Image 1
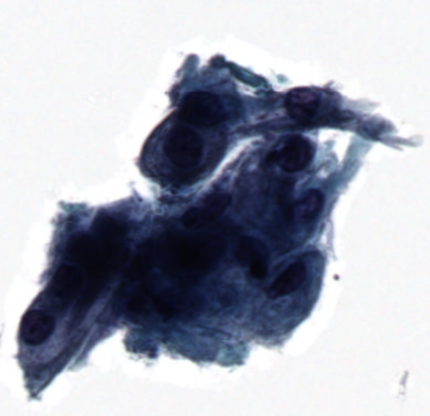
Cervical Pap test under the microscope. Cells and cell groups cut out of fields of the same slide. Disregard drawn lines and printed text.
The finding here is parabasal cell(s).
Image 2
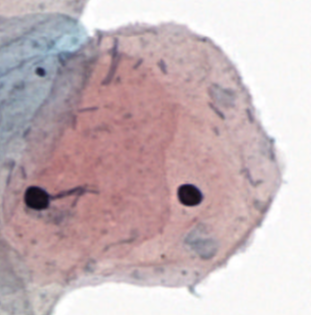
Read as superficial squamous cell(s).
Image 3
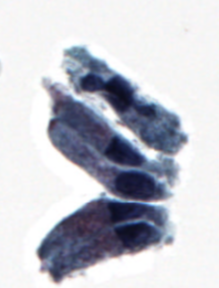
Seen here: endocervical glandular cell(s) (category: normal cellular component).
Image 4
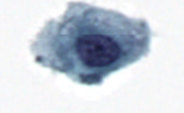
Interpretation: parabasal cell(s).
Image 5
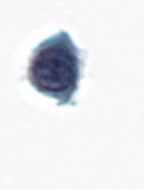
The finding here is basal cell(s).